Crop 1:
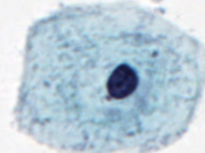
Cervical cytology, Papanicolaou stain.
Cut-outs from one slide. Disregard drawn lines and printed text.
{"finding": "intermediate squamous cell(s)", "category": "normal cellular component"}
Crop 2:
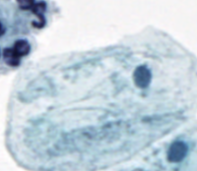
{"finding": "superficial squamous cell(s)", "category": "normal cellular component"}
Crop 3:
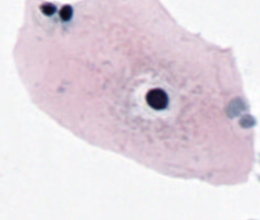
{"finding": "superficial squamous cell(s)", "category": "normal cellular component"}